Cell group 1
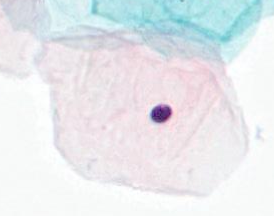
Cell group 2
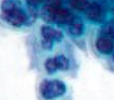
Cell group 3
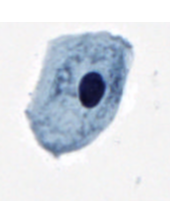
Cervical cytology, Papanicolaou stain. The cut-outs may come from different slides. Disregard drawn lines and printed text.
Cell group 1: superficial squamous cell(s)
Cell group 2: polymorphonuclear neutrophil(s)
Cell group 3: intermediate squamous cell(s)